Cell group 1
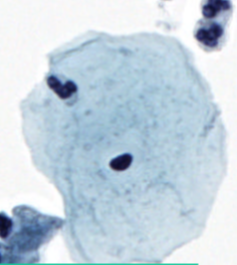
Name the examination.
Papanicolaou-stained cervical cytology.
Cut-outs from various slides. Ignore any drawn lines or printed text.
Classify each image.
Read as superficial squamous cell(s).
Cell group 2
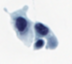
The finding here is ASC-H.
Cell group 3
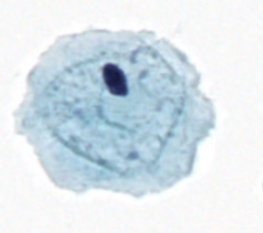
Interpretation: intermediate squamous cell(s).
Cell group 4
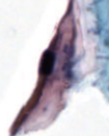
The finding here is superficial squamous cell(s).
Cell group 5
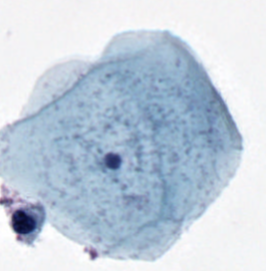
Seen here: superficial squamous cell(s) (category: normal cellular component).